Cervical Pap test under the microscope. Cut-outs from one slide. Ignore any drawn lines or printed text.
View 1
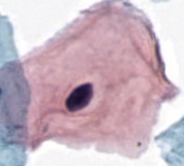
Finding: superficial squamous cell(s)
Category: normal cellular component
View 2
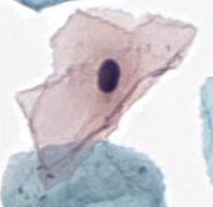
Finding: superficial squamous cell(s)
Category: normal cellular component
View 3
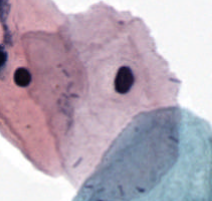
Finding: superficial squamous cell(s)
Category: normal cellular component
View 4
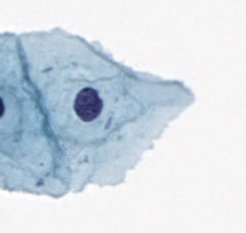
Finding: intermediate squamous cell(s)
Category: normal cellular component
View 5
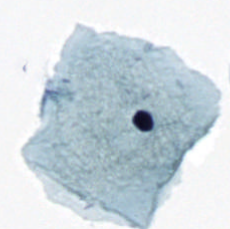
Finding: superficial squamous cell(s)
Category: normal cellular component